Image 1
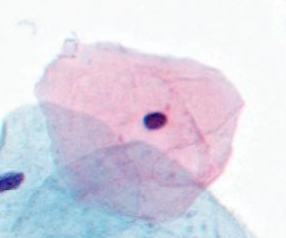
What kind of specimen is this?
Papanicolaou-stained cervical cytology.
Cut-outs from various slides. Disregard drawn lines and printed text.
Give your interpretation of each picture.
Superficial squamous cell(s). Category: normal cellular component.
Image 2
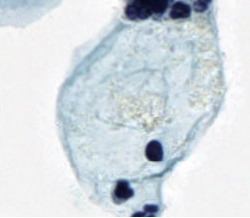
Superficial squamous cell(s).
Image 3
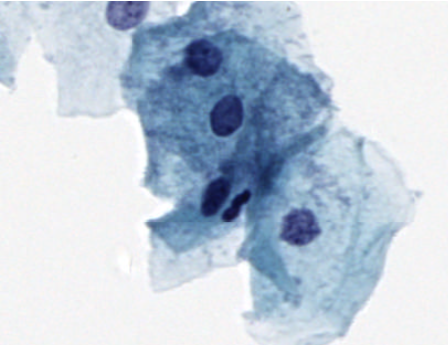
Interpretation: superficial squamous cell(s).
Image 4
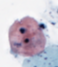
Superficial squamous cell(s). Category: normal cellular component.
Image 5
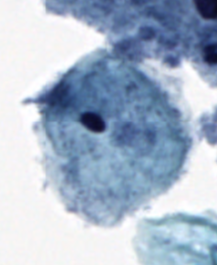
Read as Gardnerella vaginalis.